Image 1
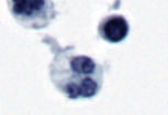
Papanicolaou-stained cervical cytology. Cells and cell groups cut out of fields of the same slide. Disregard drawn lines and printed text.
This shows neutrophil(s).
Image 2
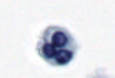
The finding here is neutrophil(s).
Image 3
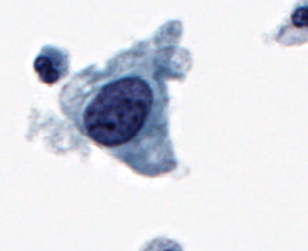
Read as low-grade squamous intraepithelial lesion (LSIL).
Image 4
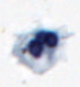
This shows neutrophil(s).